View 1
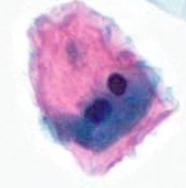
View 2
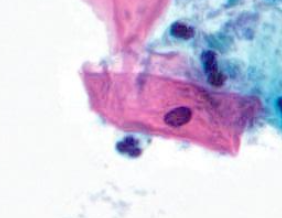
Gynecologic cytology (Pap test).
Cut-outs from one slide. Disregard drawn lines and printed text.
View 1: superficial squamous cell(s)
View 2: superficial squamous cell(s)